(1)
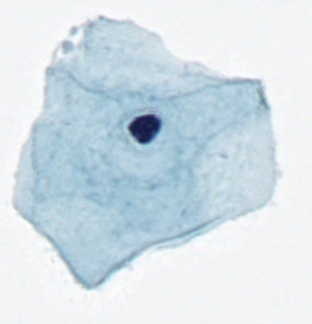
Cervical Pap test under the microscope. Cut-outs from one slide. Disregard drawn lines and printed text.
This shows superficial squamous cell(s).
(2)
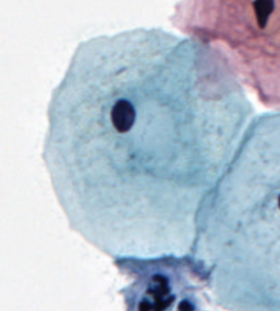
Intermediate squamous cell(s).
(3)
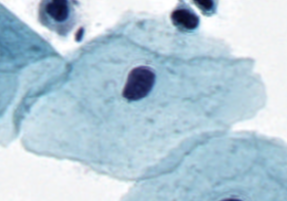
This shows intermediate squamous cell(s).